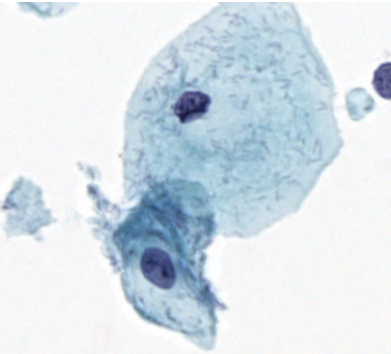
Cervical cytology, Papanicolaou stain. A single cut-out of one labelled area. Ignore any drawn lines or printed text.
{"finding": "intermediate squamous cell(s)", "category": "normal cellular component"}